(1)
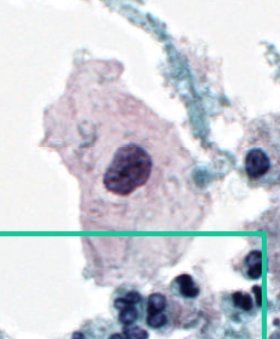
Papanicolaou-stained cervical cytology.
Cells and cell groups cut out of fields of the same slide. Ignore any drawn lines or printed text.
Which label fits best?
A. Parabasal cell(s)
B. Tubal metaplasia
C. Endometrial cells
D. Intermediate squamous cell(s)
D. Intermediate squamous cell(s)
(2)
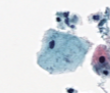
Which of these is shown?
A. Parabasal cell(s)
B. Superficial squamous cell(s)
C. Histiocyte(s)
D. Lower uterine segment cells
B. Superficial squamous cell(s)
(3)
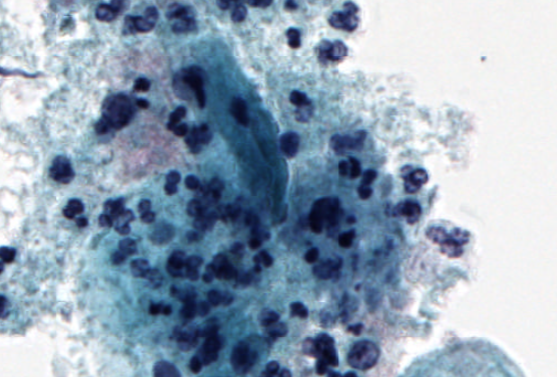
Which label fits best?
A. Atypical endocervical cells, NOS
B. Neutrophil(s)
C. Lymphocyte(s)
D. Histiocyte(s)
B. Neutrophil(s)